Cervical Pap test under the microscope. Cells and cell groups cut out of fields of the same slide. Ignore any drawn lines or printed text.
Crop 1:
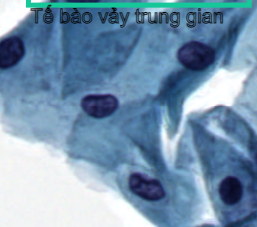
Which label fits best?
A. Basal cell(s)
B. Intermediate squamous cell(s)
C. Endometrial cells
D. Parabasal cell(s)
B. Intermediate squamous cell(s)
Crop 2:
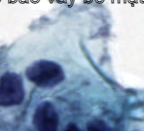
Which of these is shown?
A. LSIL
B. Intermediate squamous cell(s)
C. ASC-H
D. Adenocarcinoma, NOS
B. Intermediate squamous cell(s)